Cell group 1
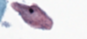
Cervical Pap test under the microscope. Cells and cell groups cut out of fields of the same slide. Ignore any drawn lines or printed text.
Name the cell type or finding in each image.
Interpretation: superficial squamous cell(s).
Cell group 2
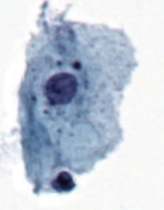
The finding here is intermediate squamous cell(s).
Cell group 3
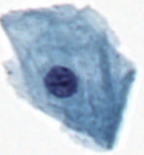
Seen here: intermediate squamous cell(s) (category: normal cellular component).
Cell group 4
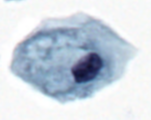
Read as intermediate squamous cell(s).